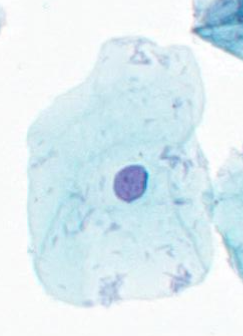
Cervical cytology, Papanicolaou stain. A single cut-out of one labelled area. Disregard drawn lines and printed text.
Intermediate squamous cell(s).